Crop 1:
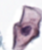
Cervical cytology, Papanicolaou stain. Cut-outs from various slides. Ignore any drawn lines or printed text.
{"finding": "ASC-US", "category": "epithelial cell abnormality, squamous"}
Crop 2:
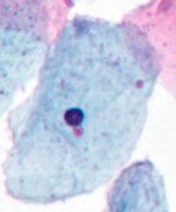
{"finding": "superficial squamous cell(s)", "category": "normal cellular component"}
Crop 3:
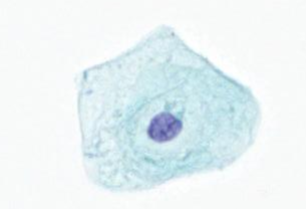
{"finding": "intermediate squamous cell(s)", "category": "normal cellular component"}
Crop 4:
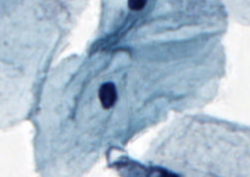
{"finding": "superficial squamous cell(s)", "category": "normal cellular component"}